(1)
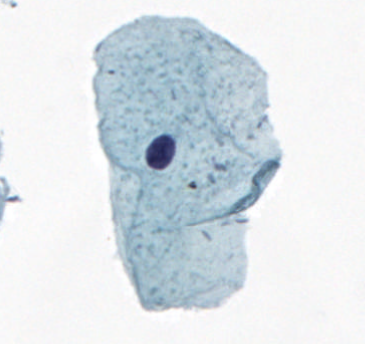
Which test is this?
Gynecologic cytology (Pap test).
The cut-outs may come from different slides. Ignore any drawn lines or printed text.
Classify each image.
Seen here: superficial squamous cell(s) (category: normal cellular component).
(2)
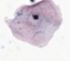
The finding here is superficial squamous cell(s).
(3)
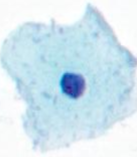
Seen here: intermediate squamous cell(s) (category: normal cellular component).
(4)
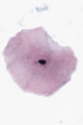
Superficial squamous cell(s).